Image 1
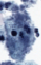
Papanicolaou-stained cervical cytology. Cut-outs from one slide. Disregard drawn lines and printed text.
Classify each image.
Seen here: Gardnerella vaginalis (category: organism).
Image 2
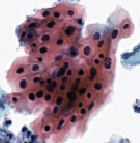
ASC-US.
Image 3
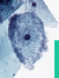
This shows Gardnerella vaginalis.
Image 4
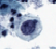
Read as HSIL.
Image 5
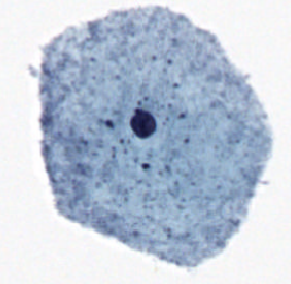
Seen here: Gardnerella vaginalis (category: organism).
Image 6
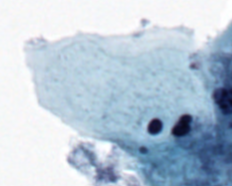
The finding here is superficial squamous cell(s).
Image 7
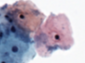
The finding here is superficial squamous cell(s).
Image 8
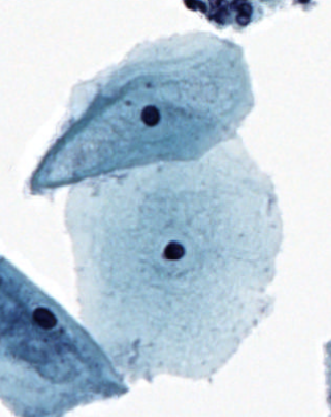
The finding here is superficial squamous cell(s).